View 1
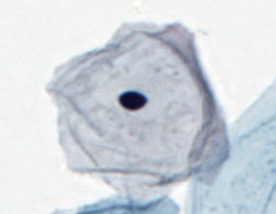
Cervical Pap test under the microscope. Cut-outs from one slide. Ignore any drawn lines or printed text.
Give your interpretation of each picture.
Superficial squamous cell(s).
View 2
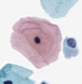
Seen here: superficial squamous cell(s) (category: normal cellular component).
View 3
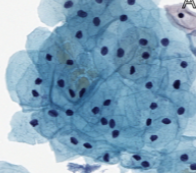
This shows intermediate squamous cell(s).
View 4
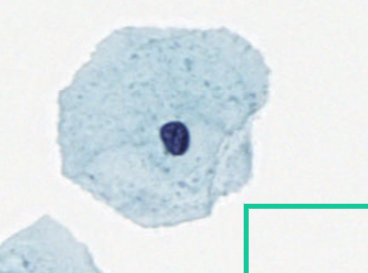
Read as intermediate squamous cell(s).